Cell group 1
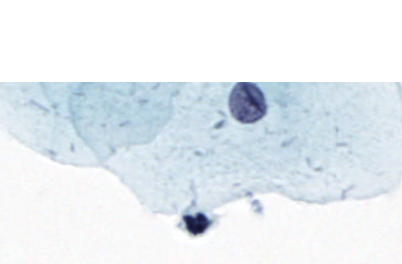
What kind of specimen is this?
Cervical Pap test under the microscope.
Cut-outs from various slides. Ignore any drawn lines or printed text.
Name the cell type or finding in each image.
The finding here is intermediate squamous cell(s).
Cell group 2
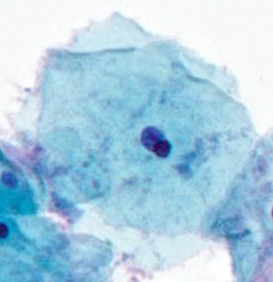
This shows intermediate squamous cell(s).